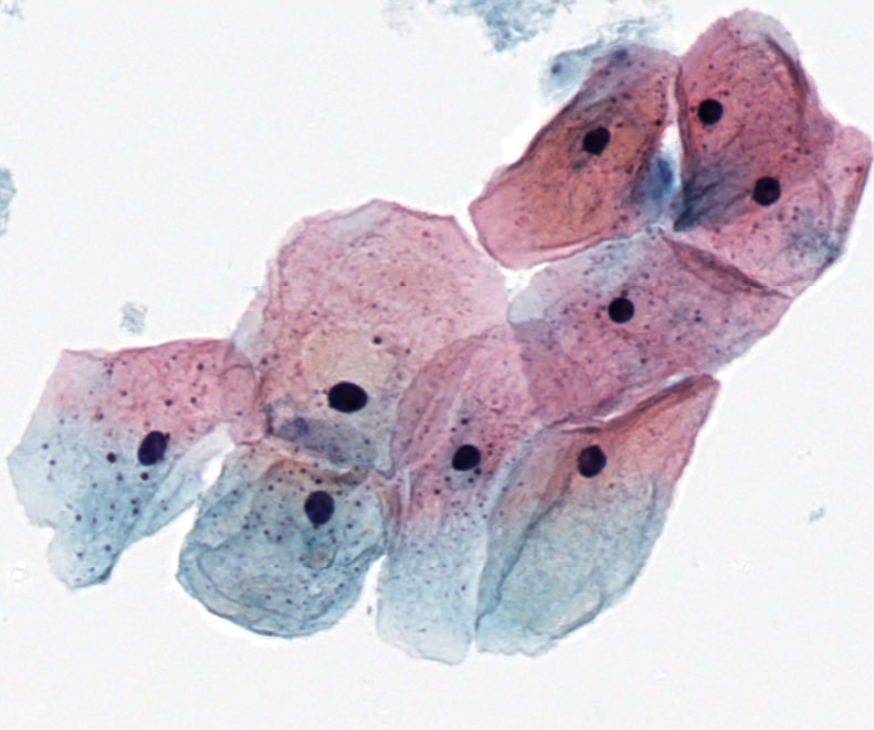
Pap test, light microscopy.
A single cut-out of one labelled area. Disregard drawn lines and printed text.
{"finding": "superficial squamous cell(s)", "category": "normal cellular component"}